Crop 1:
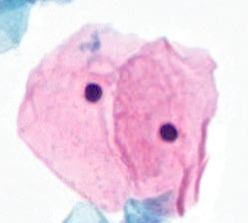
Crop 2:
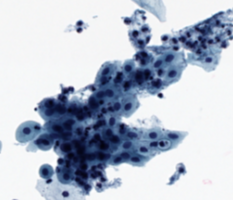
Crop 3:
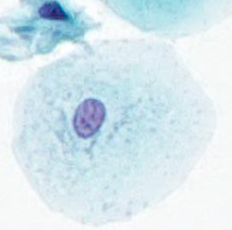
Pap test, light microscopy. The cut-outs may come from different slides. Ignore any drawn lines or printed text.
Crop 1: superficial squamous cell(s)
Crop 2: squamous metaplasia
Crop 3: intermediate squamous cell(s)